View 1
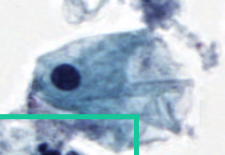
Pap test, light microscopy.
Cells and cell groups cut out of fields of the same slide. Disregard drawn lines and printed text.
Read as superficial squamous cell(s).
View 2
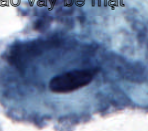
Superficial squamous cell(s).
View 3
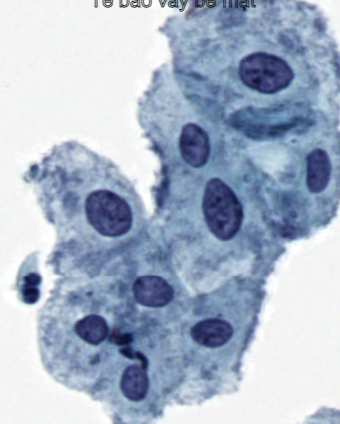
The finding here is Gardnerella vaginalis (shift in flora suggestive of bacterial vaginosis).
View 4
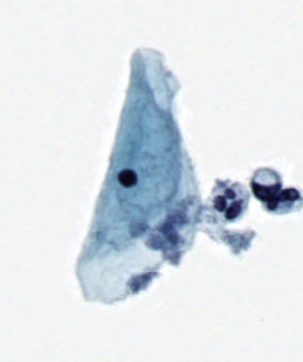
Superficial squamous cell(s). Category: normal cellular component.
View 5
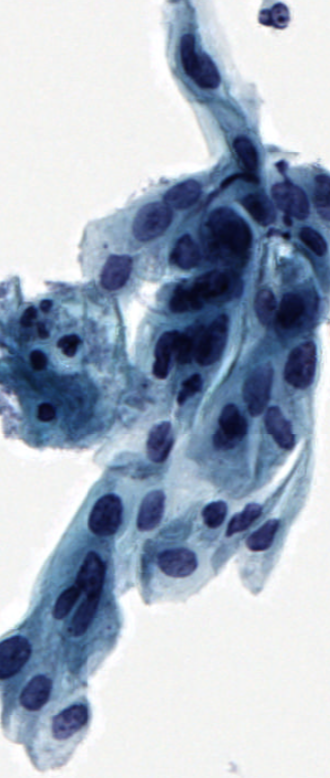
Squamous metaplasia. Category: non-neoplastic finding.
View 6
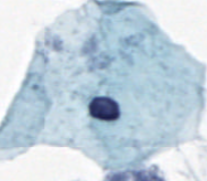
Superficial squamous cell(s). Category: normal cellular component.
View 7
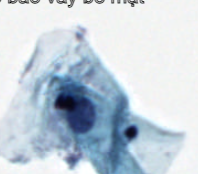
Intermediate squamous cell(s).
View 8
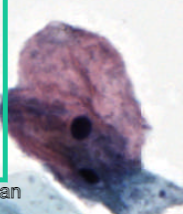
Read as superficial squamous cell(s).